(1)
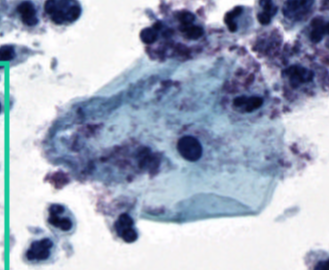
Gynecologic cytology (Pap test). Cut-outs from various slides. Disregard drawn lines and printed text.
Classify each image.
Gardnerella vaginalis. Category: organism.
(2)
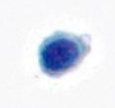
High-grade squamous intraepithelial lesion (HSIL).
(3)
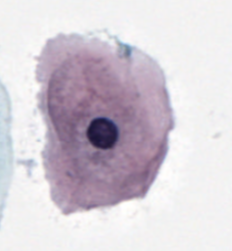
Seen here: intermediate squamous cell(s) (category: normal cellular component).
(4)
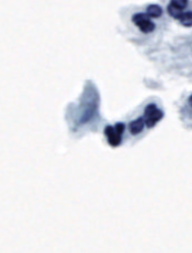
Read as Trichomonas vaginalis.